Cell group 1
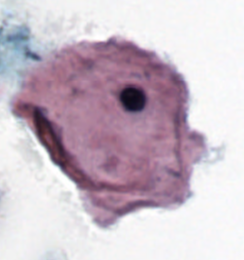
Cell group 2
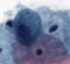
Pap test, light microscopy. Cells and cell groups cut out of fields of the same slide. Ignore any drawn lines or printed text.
Cell group 1: superficial squamous cell(s)
Cell group 2: squamous metaplasia